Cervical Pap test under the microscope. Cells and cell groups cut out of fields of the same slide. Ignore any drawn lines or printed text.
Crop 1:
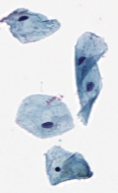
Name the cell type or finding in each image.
Seen here: intermediate squamous cell(s) (category: normal cellular component).
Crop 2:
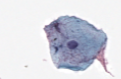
This shows intermediate squamous cell(s).
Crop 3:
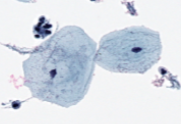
Read as intermediate squamous cell(s).
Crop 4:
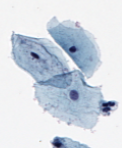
This shows intermediate squamous cell(s).
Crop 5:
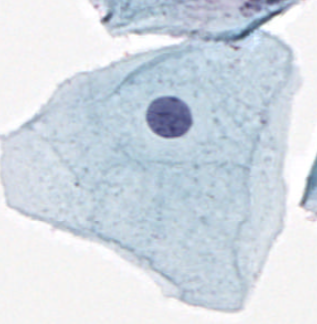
Intermediate squamous cell(s).
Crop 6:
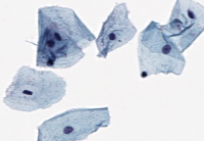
Intermediate squamous cell(s). Category: normal cellular component.
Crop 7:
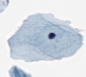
Seen here: intermediate squamous cell(s) (category: normal cellular component).
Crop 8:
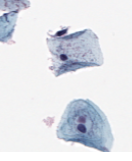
Interpretation: intermediate squamous cell(s).